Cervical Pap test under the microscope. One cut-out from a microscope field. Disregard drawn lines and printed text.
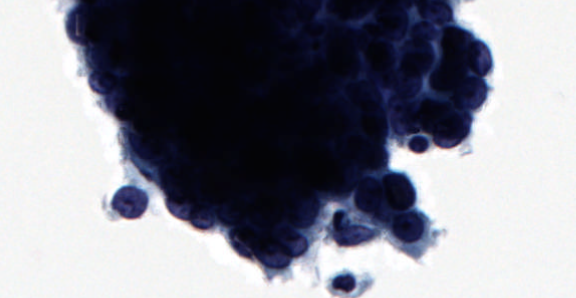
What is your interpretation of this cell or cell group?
Atypical squamous cells, cannot exclude HSIL (ASC-H).